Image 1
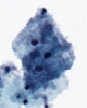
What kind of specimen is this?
Cervical cytology, Papanicolaou stain.
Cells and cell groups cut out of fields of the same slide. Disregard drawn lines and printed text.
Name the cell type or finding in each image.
Gardnerella vaginalis (shift in flora suggestive of bacterial vaginosis).
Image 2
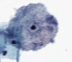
Gardnerella vaginalis (shift in flora suggestive of bacterial vaginosis).
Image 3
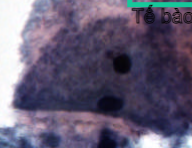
Read as Gardnerella vaginalis (shift in flora suggestive of bacterial vaginosis).
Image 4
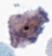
Read as Gardnerella vaginalis (shift in flora suggestive of bacterial vaginosis).